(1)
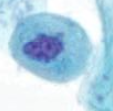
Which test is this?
Cervical Pap test under the microscope.
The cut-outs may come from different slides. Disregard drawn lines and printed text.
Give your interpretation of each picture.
This shows squamous metaplasia.
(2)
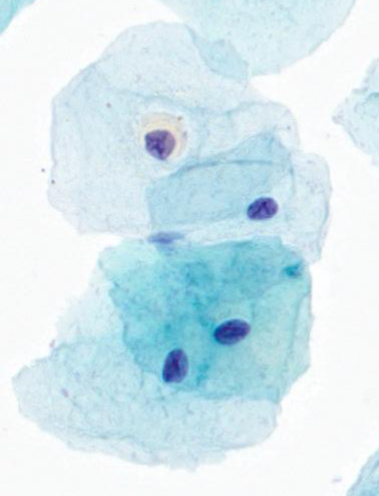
The finding here is intermediate squamous cell(s).
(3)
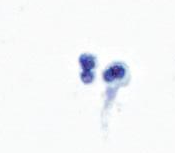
This shows polymorphonuclear neutrophil(s).
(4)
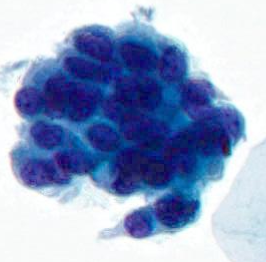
Seen here: endocervical glandular cell(s) (category: normal cellular component).
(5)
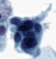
ASC-H.